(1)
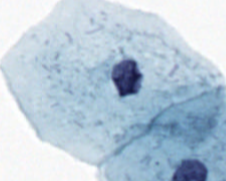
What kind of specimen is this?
Cervical cytology, Papanicolaou stain.
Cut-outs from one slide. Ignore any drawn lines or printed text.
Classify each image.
The finding here is intermediate squamous cell(s).
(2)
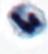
The finding here is neutrophil(s).
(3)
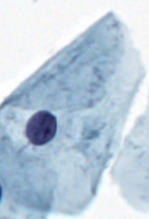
The finding here is intermediate squamous cell(s).
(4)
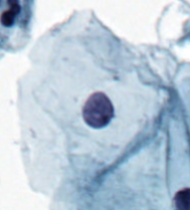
Interpretation: intermediate squamous cell(s).